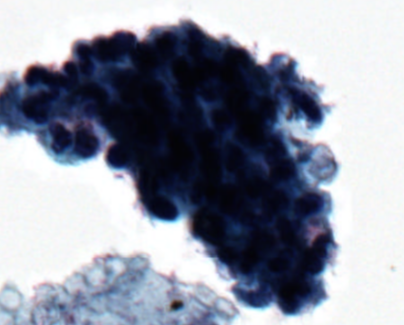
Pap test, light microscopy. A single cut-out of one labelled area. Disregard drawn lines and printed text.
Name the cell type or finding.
Endocervical cell(s).